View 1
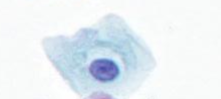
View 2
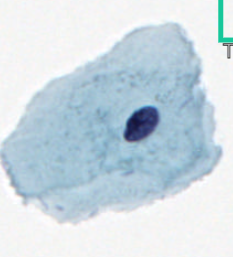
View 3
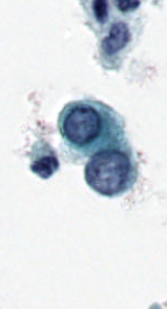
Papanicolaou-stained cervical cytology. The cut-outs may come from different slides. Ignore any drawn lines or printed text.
View 1: squamous cell(s) with a perinuclear halo
View 2: intermediate squamous cell(s)
View 3: HSIL